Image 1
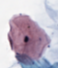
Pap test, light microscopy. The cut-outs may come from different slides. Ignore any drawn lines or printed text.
The finding here is superficial squamous cell(s).
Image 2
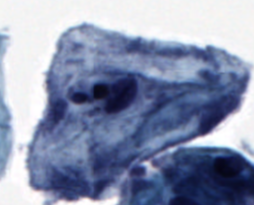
Interpretation: Gardnerella vaginalis (shift in flora suggestive of bacterial vaginosis).
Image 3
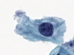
LSIL. Category: epithelial cell abnormality, squamous.
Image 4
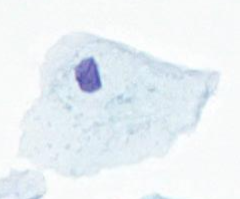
Read as intermediate squamous cell(s).
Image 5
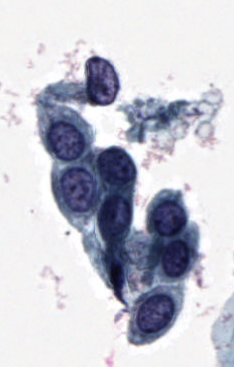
Seen here: atypical glandular cells, NOS (category: epithelial cell abnormality, glandular).